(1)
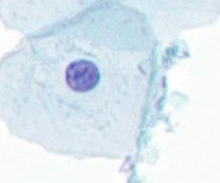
Cervical cytology, Papanicolaou stain.
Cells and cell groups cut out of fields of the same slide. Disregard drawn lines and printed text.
Intermediate squamous cell(s). Category: normal cellular component.
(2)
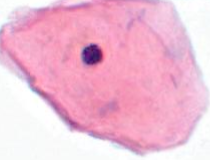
This shows superficial squamous cell(s).
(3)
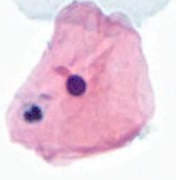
Superficial squamous cell(s). Category: normal cellular component.
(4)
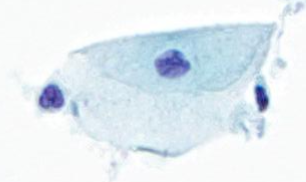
Intermediate squamous cell(s). Category: normal cellular component.
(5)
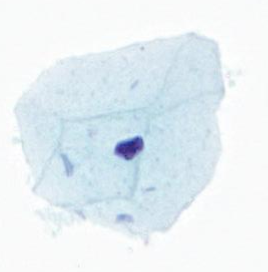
This shows superficial squamous cell(s).
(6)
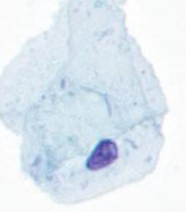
The finding here is intermediate squamous cell(s).